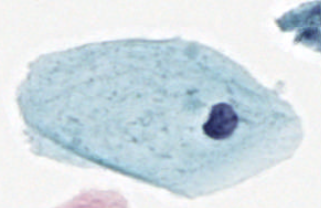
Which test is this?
Cervical cytology, Papanicolaou stain.
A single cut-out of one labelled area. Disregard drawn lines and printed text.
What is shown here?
The finding here is intermediate squamous cell(s).